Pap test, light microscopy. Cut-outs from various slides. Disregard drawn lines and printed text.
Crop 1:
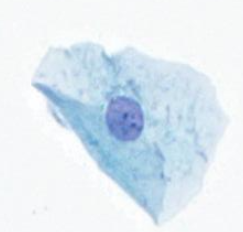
The finding here is intermediate squamous cell(s).
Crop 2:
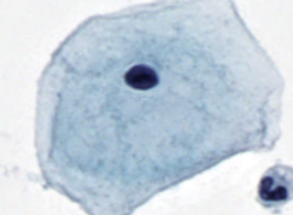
Seen here: superficial squamous cell(s) (category: normal cellular component).
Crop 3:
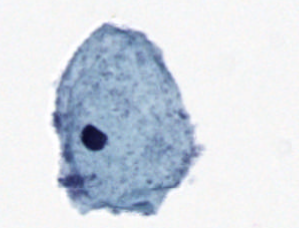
Gardnerella vaginalis.
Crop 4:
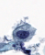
Atypical squamous cells of undetermined significance (ASC-US). Category: epithelial cell abnormality, squamous.
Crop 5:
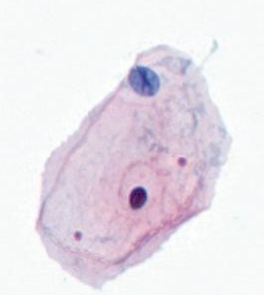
Seen here: superficial squamous cell(s) (category: normal cellular component).
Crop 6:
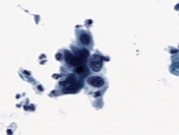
Interpretation: ASC-H.